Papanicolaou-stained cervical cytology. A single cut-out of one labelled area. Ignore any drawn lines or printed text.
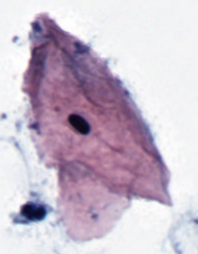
Seen here: superficial squamous cell(s) (category: normal cellular component).